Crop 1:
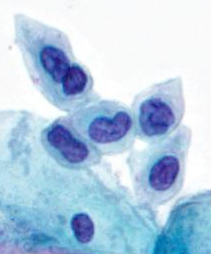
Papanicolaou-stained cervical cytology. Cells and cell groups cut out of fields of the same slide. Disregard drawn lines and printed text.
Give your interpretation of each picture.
Read as HSIL.
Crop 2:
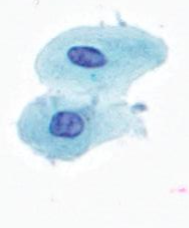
Parabasal cell(s).
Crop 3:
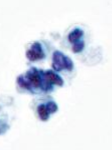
This shows neutrophil(s).